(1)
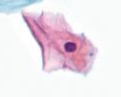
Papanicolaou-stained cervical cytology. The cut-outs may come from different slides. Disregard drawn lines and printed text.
Superficial squamous cell(s).
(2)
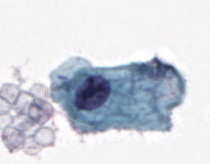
Intermediate squamous cell(s).
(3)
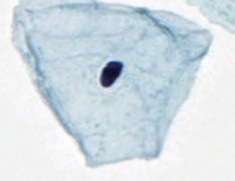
The finding here is superficial squamous cell(s).
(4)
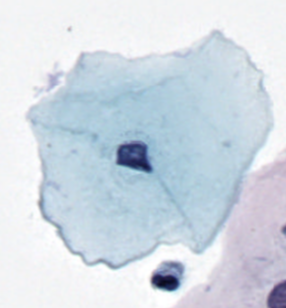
This shows intermediate squamous cell(s).
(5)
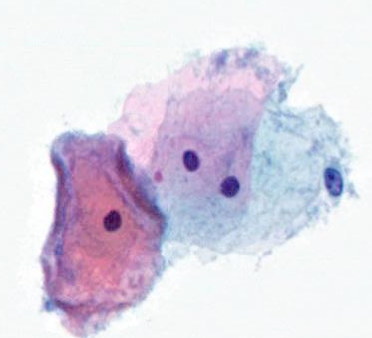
This shows superficial squamous cell(s).